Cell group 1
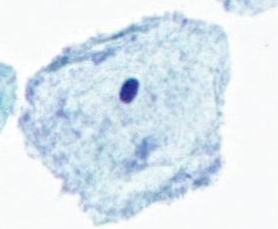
Pap test, light microscopy.
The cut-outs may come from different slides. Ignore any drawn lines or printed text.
Read as Gardnerella vaginalis.
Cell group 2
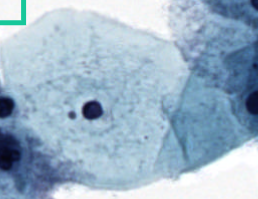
Superficial squamous cell(s). Category: normal cellular component.
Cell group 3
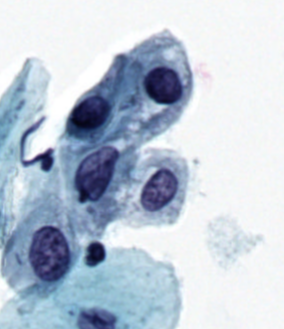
Low-grade squamous intraepithelial lesion (LSIL).
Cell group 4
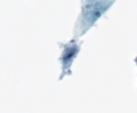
Trichomonas vaginalis.
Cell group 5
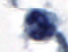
Interpretation: polymorphonuclear neutrophil(s).
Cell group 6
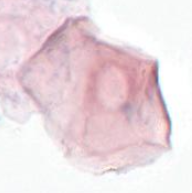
Seen here: superficial squamous cell(s) (category: normal cellular component).
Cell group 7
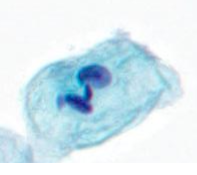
Interpretation: intermediate squamous cell(s).
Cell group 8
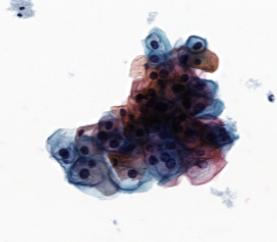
This shows low-grade squamous intraepithelial lesion (LSIL).